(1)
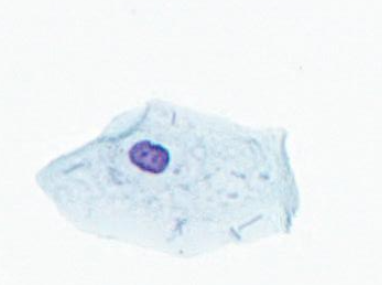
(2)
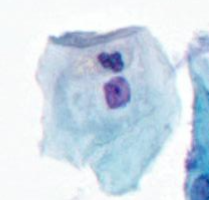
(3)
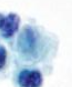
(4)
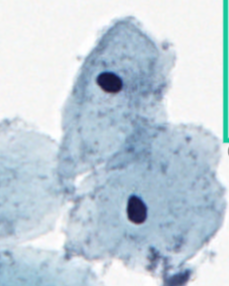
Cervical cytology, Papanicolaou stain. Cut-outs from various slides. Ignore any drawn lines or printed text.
Image 1: superficial squamous cell(s)
Image 2: intermediate squamous cell(s)
Image 3: Trichomonas vaginalis
Image 4: intermediate squamous cell(s)